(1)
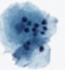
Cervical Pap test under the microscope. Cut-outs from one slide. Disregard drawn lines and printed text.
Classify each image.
Intermediate squamous cell(s).
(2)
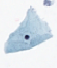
Interpretation: superficial squamous cell(s).
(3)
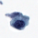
Interpretation: HSIL.
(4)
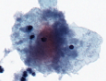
Read as Gardnerella vaginalis (shift in flora suggestive of bacterial vaginosis).
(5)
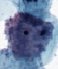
Gardnerella vaginalis (shift in flora suggestive of bacterial vaginosis).